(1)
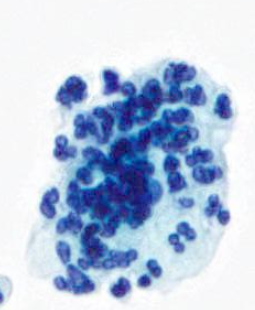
Pap test, light microscopy.
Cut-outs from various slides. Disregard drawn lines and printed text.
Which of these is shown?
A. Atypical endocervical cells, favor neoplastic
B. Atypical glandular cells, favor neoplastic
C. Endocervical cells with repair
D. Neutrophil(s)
D. Neutrophil(s)
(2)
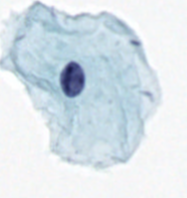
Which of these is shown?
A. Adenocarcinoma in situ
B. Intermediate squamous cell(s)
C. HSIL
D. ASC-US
B. Intermediate squamous cell(s)
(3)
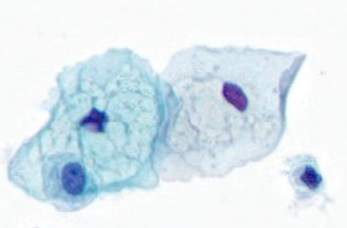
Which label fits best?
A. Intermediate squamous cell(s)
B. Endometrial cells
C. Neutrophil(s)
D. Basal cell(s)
A. Intermediate squamous cell(s)